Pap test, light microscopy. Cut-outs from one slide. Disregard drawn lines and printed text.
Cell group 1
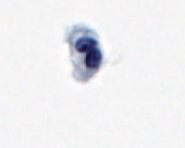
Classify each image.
This shows neutrophil(s).
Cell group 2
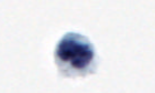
The finding here is neutrophil(s).
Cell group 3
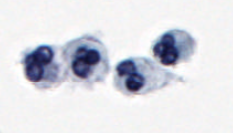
Interpretation: neutrophil(s).
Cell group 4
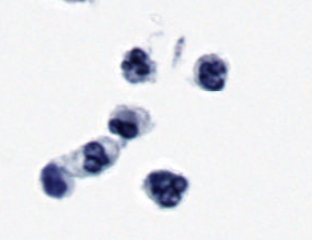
This shows neutrophil(s).
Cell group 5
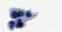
This shows neutrophil(s).
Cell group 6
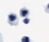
Interpretation: neutrophil(s).